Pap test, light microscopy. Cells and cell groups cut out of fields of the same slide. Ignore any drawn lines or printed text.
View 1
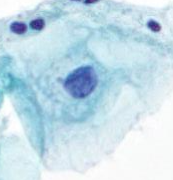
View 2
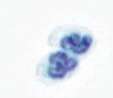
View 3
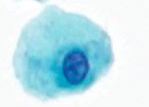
View 1: intermediate squamous cell(s)
View 2: polymorphonuclear neutrophil(s)
View 3: intermediate squamous cell(s)